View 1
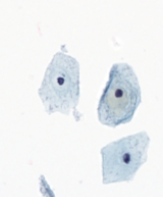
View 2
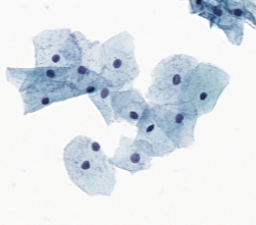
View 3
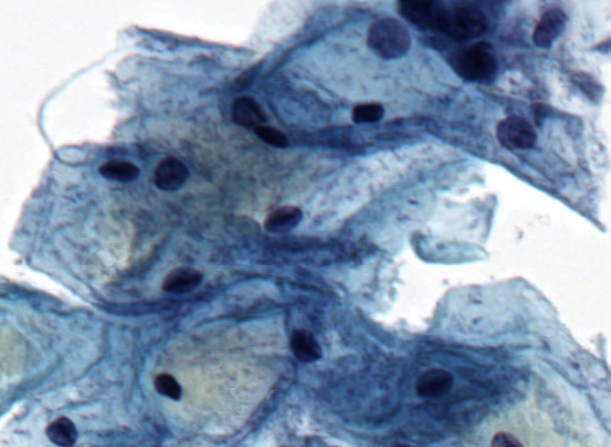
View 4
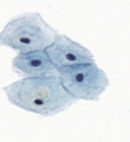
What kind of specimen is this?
Papanicolaou-stained cervical cytology.
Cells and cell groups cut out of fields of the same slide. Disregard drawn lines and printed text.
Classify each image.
View 1: intermediate squamous cell(s)
View 2: intermediate squamous cell(s)
View 3: intermediate squamous cell(s)
View 4: intermediate squamous cell(s)